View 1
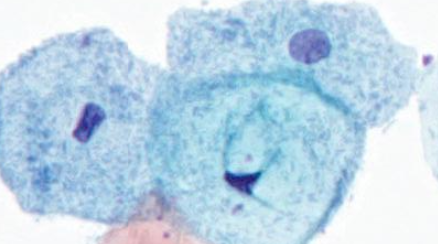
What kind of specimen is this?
Pap test, light microscopy.
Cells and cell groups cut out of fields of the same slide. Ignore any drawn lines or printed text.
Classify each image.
Interpretation: Gardnerella vaginalis (shift in flora suggestive of bacterial vaginosis).
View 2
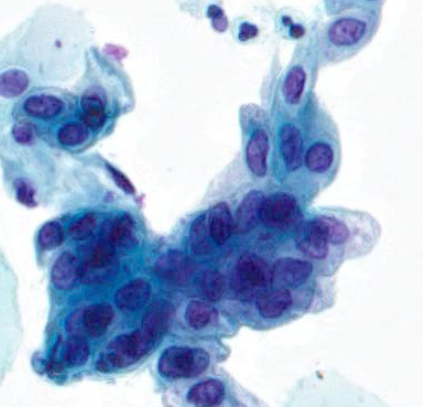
Seen here: atypical squamous cells, cannot exclude HSIL (ASC-H) (category: epithelial cell abnormality, squamous).
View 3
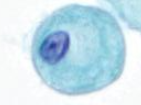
The finding here is squamous metaplasia.
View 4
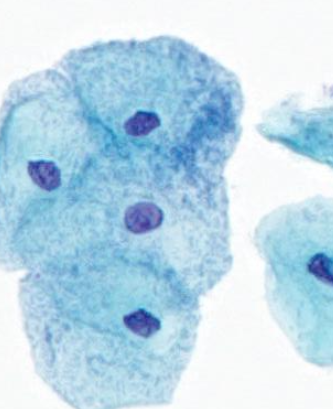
Interpretation: Gardnerella vaginalis (shift in flora suggestive of bacterial vaginosis).
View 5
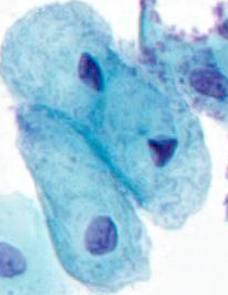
Read as Gardnerella vaginalis (shift in flora suggestive of bacterial vaginosis).